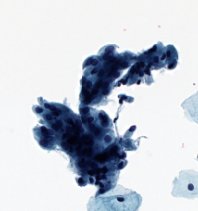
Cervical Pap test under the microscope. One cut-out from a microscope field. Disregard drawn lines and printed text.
{"finding": "squamous metaplasia", "category": "non-neoplastic finding"}